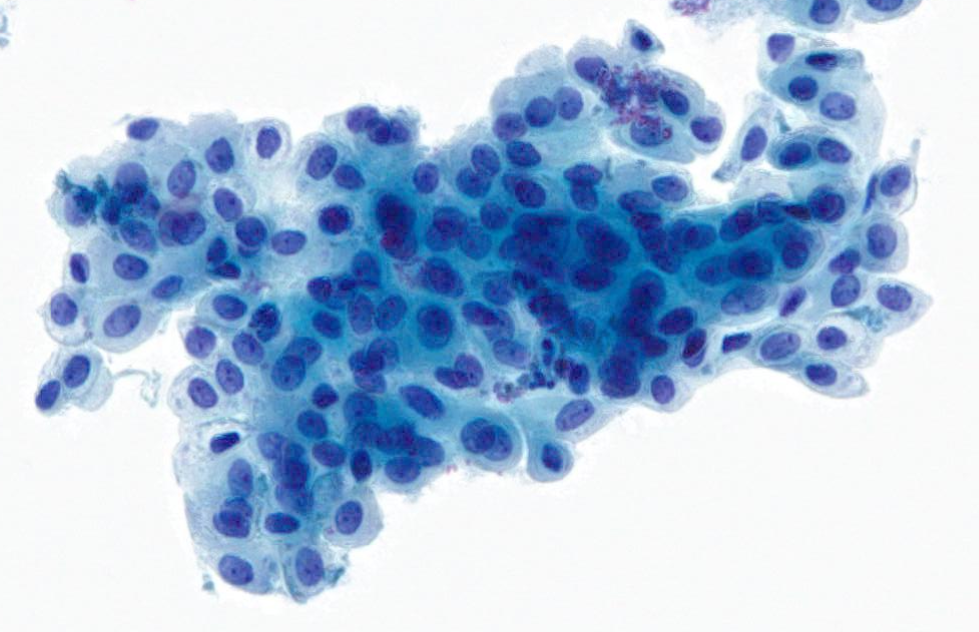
Papanicolaou-stained cervical cytology.
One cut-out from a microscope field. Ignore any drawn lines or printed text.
Finding: squamous metaplasia
Category: non-neoplastic finding